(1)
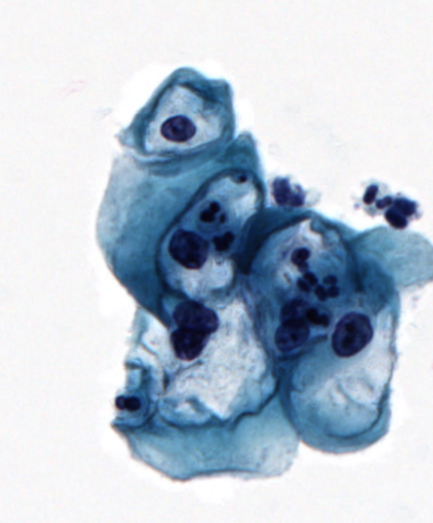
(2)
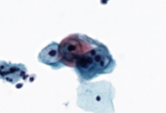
Papanicolaou-stained cervical cytology.
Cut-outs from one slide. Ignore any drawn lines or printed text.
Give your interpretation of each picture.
Image 1: low-grade squamous intraepithelial lesion (LSIL)
Image 2: low-grade squamous intraepithelial lesion (LSIL)